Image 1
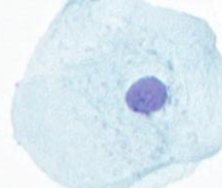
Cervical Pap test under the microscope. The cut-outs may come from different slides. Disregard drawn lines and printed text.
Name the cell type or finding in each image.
This shows intermediate squamous cell(s).
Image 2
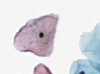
Interpretation: superficial squamous cell(s).
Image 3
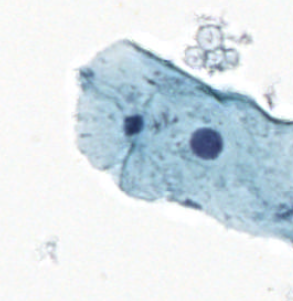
This shows intermediate squamous cell(s).
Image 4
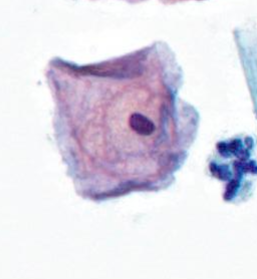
Read as superficial squamous cell(s).